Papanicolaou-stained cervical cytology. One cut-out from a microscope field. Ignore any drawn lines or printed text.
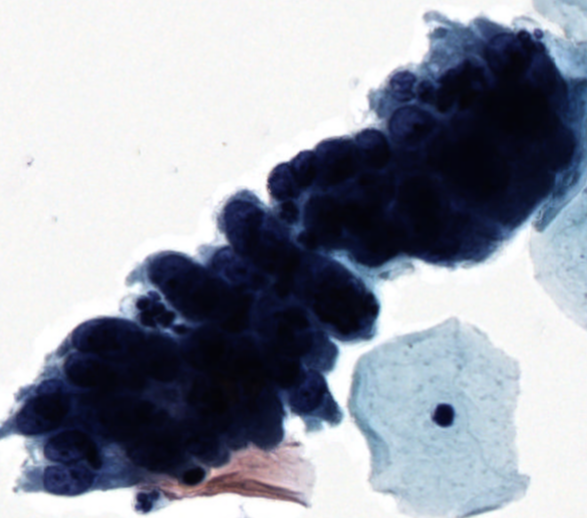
Atypical glandular cells, favor neoplastic (AGC-FN).